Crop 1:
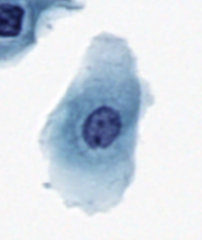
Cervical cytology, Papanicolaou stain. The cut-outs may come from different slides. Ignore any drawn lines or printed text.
{"finding": "intermediate squamous cell(s)", "category": "normal cellular component"}
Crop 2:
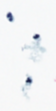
{"finding": "neutrophil(s)"}
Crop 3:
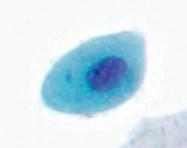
{"finding": "squamous metaplasia", "category": "non-neoplastic finding"}
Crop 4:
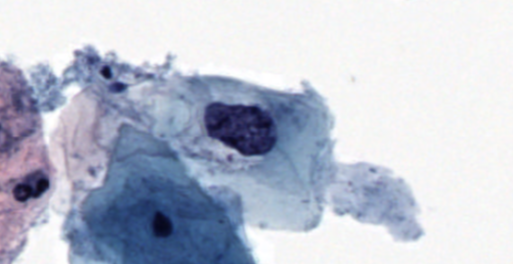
{"finding": "LSIL", "category": "epithelial cell abnormality, squamous"}
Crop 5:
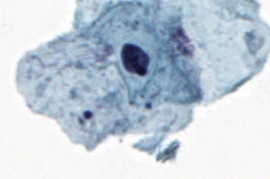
{"finding": "LSIL", "category": "epithelial cell abnormality, squamous"}